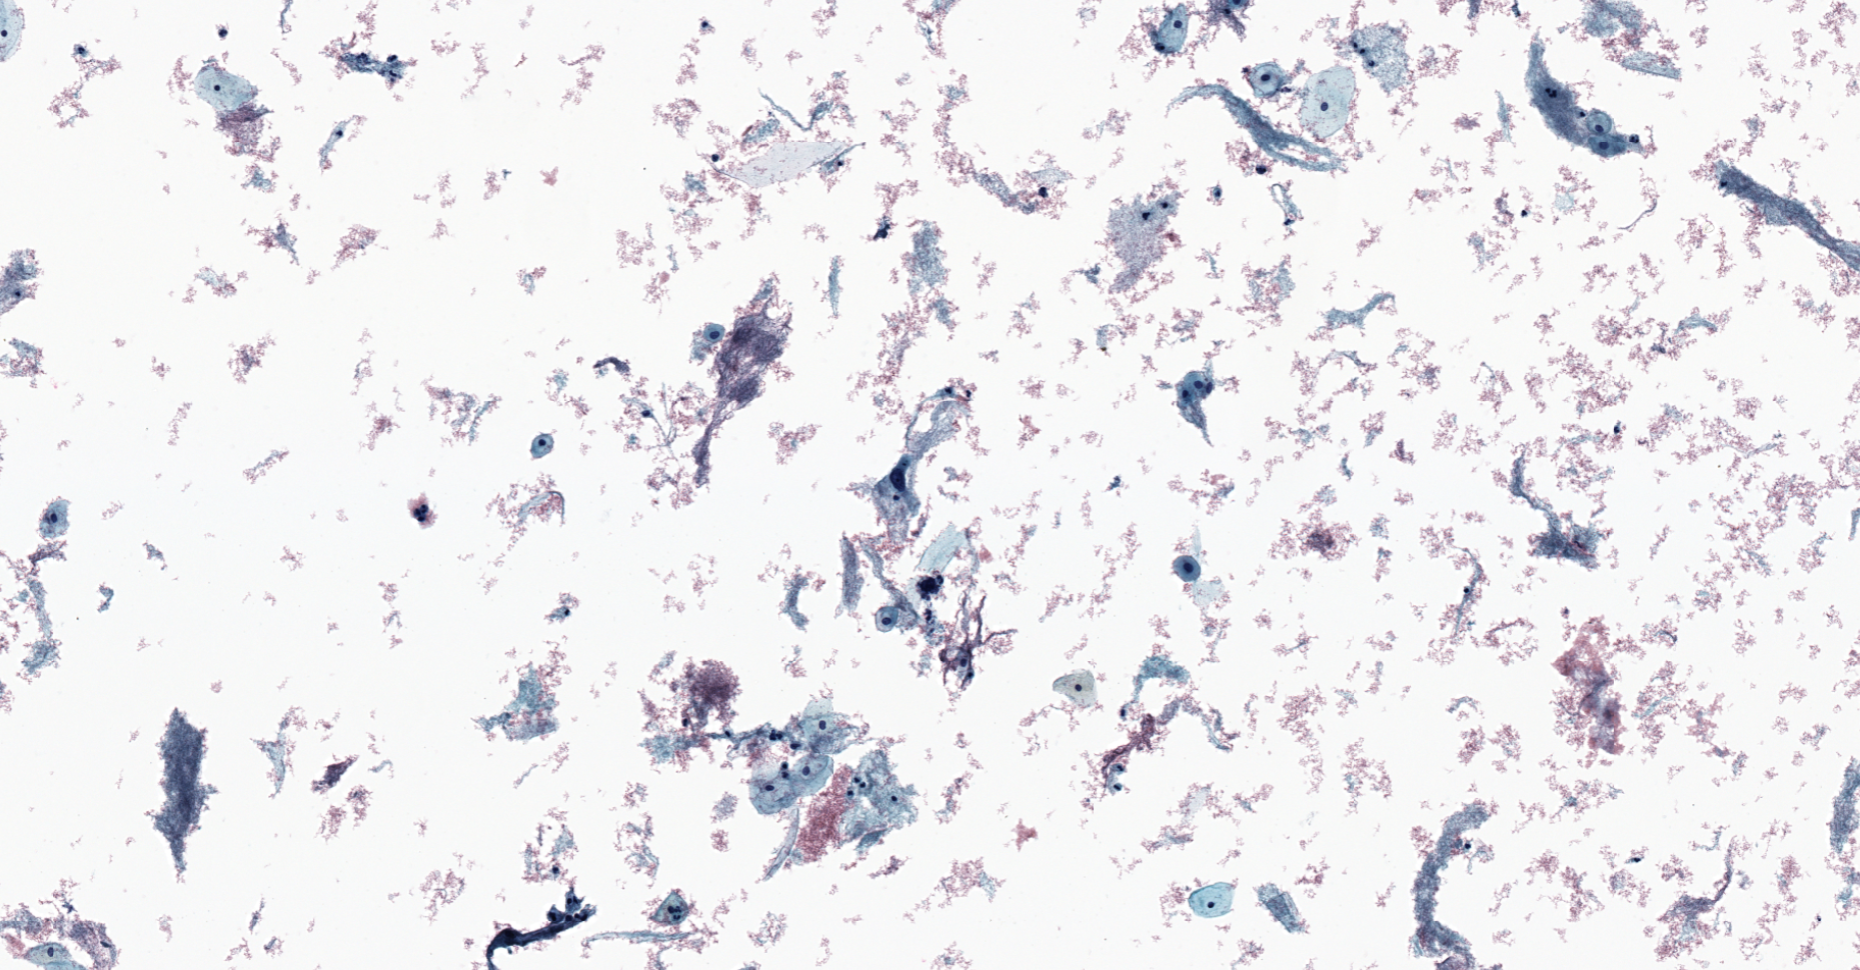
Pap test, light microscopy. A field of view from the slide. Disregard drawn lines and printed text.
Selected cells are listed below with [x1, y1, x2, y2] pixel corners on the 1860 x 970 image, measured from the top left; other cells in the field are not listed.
1. Parabasal cell(s): [519, 426, 574, 477]